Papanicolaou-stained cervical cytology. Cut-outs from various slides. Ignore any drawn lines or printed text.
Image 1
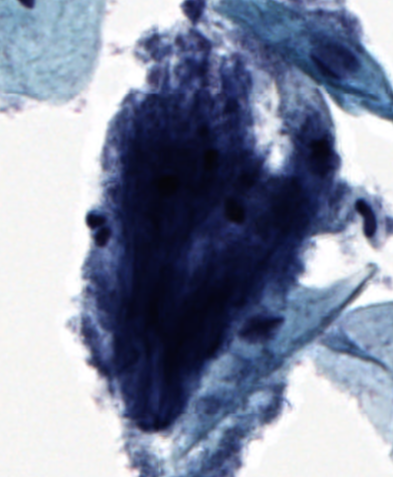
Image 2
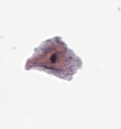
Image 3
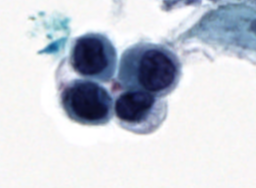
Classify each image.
Image 1: Gardnerella vaginalis (shift in flora suggestive of bacterial vaginosis)
Image 2: superficial squamous cell(s)
Image 3: atypical squamous cells, cannot exclude HSIL (ASC-H)